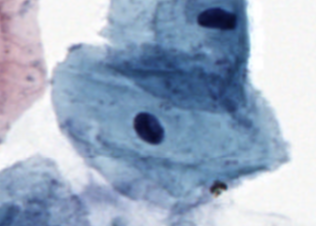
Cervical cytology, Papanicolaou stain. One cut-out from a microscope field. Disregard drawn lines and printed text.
This shows intermediate squamous cell(s).